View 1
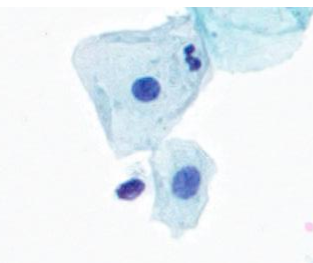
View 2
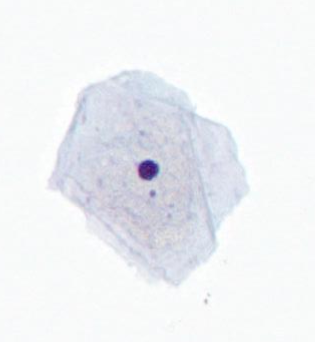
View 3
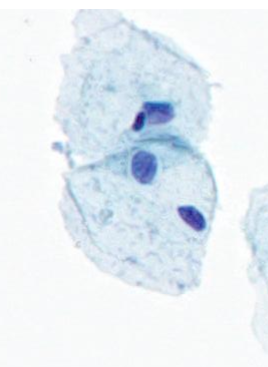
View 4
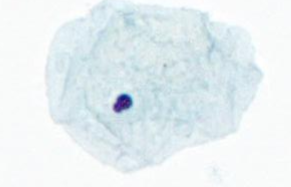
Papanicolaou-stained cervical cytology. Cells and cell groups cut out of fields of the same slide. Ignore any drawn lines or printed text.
View 1: intermediate squamous cell(s)
View 2: superficial squamous cell(s)
View 3: intermediate squamous cell(s)
View 4: superficial squamous cell(s)